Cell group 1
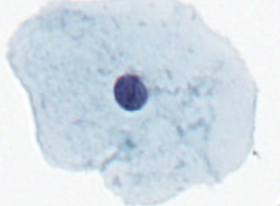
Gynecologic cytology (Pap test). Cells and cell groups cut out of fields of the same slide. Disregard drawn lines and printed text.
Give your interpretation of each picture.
The finding here is intermediate squamous cell(s).
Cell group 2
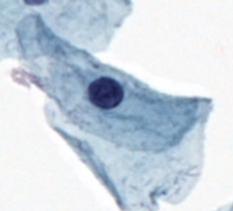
Read as intermediate squamous cell(s).
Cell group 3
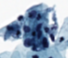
Read as polymorphonuclear neutrophil(s).
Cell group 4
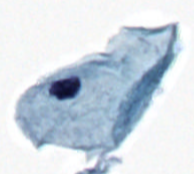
Intermediate squamous cell(s).
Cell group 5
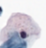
The finding here is superficial squamous cell(s).
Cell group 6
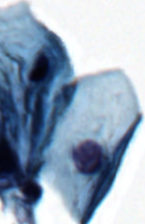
This shows intermediate squamous cell(s).